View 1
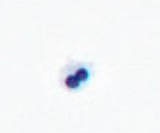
Papanicolaou-stained cervical cytology.
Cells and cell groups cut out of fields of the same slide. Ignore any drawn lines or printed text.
Polymorphonuclear neutrophil(s).
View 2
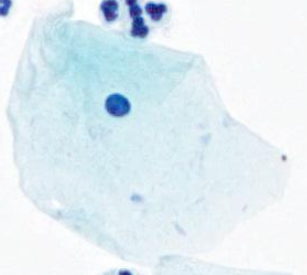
Superficial squamous cell(s). Category: normal cellular component.
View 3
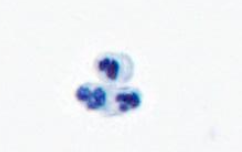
Interpretation: polymorphonuclear neutrophil(s).
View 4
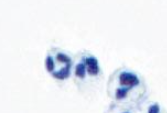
Read as polymorphonuclear neutrophil(s).
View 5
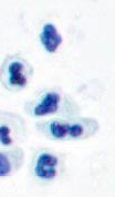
This shows polymorphonuclear neutrophil(s).
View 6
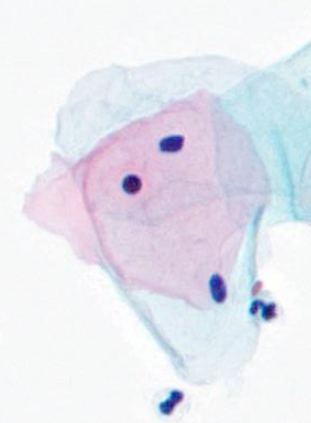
Superficial squamous cell(s). Category: normal cellular component.